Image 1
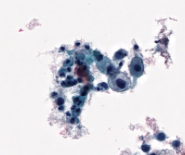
Cervical cytology, Papanicolaou stain.
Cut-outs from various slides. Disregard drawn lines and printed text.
The finding here is parabasal cell(s).
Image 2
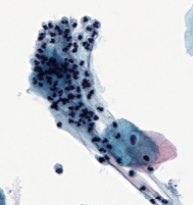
Neutrophil(s).
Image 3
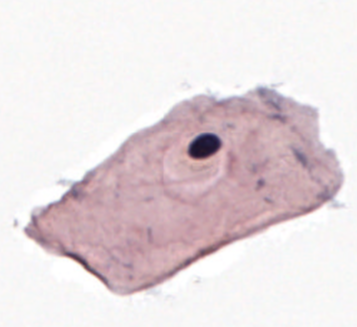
Superficial squamous cell(s). Category: normal cellular component.
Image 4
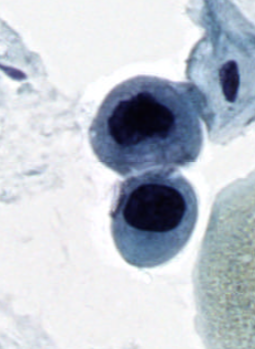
Seen here: ASC-H (category: epithelial cell abnormality, squamous).
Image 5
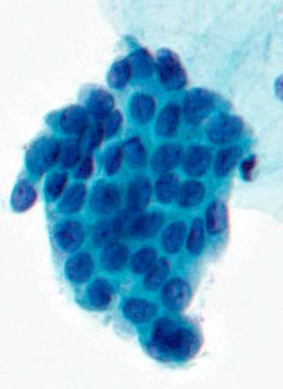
Endocervical glandular cell(s).